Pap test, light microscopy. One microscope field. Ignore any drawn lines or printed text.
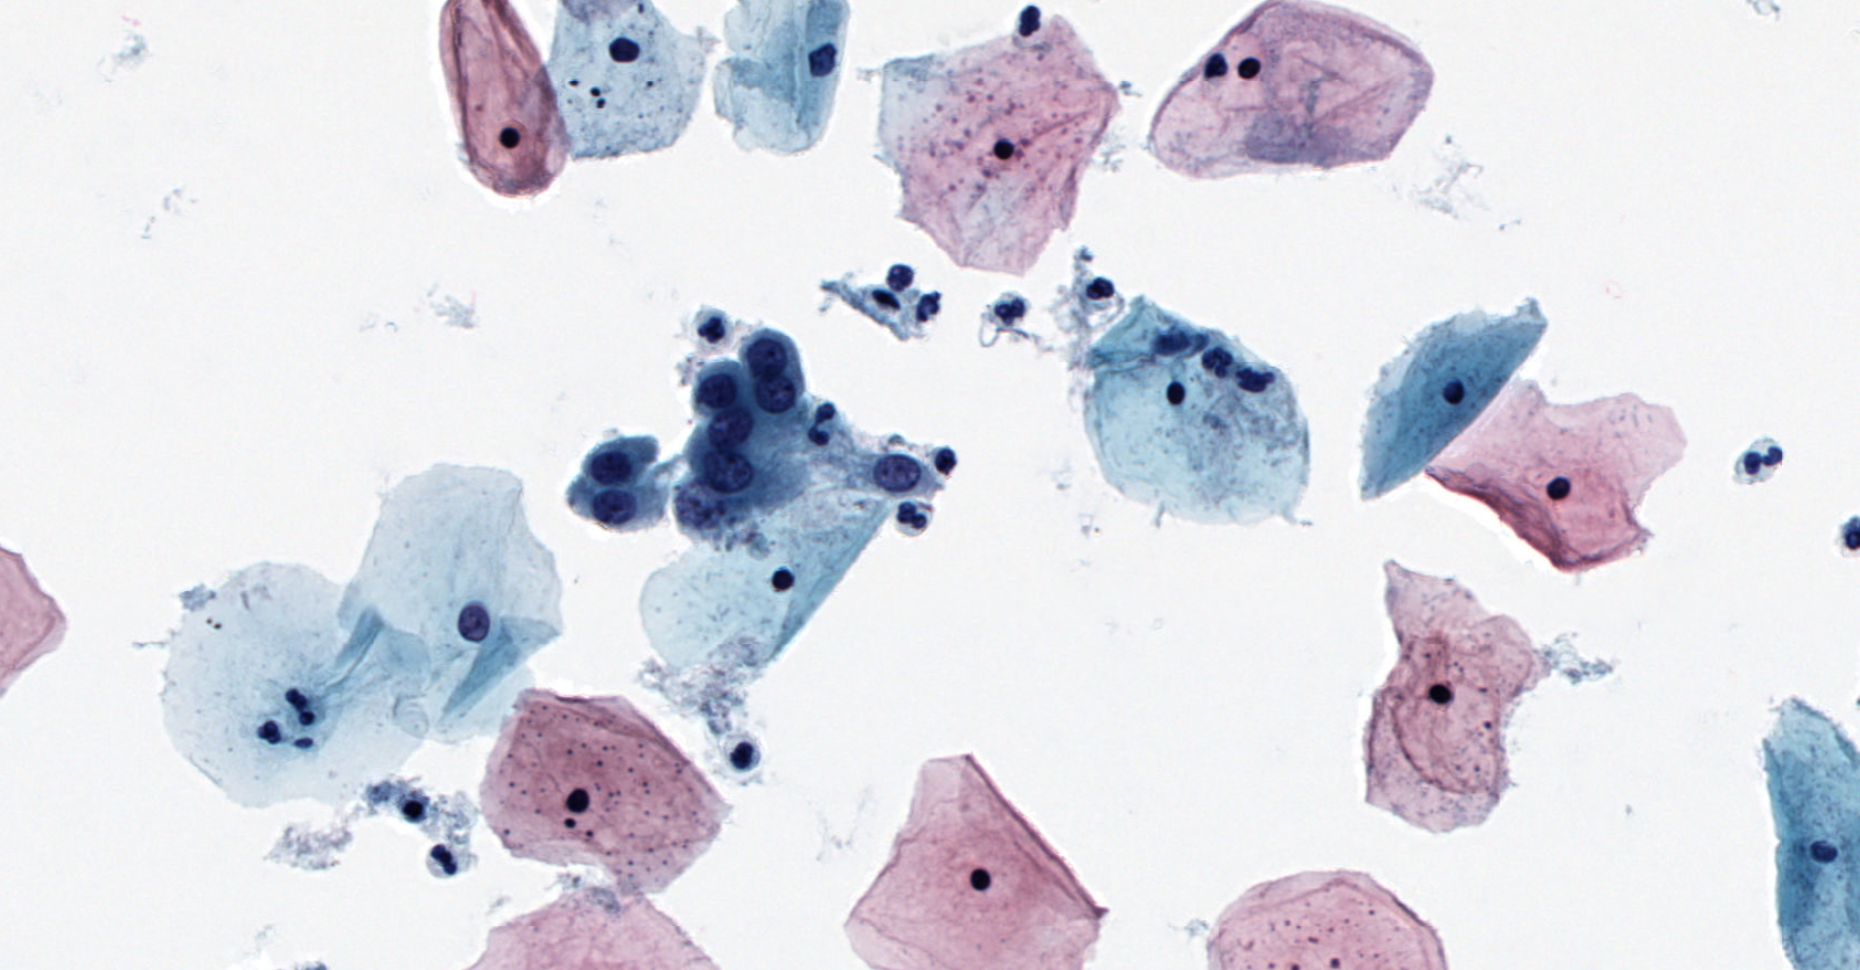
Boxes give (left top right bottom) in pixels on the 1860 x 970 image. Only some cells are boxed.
- (319 458 601 742): intermediate squamous cell(s)
- (446 670 1167 970): superficial squamous cell(s)
- (512 257 969 578): squamous metaplasia
- (852 0 1418 276): superficial squamous cell(s)
- (1346 224 1727 584): superficial squamous cell(s)